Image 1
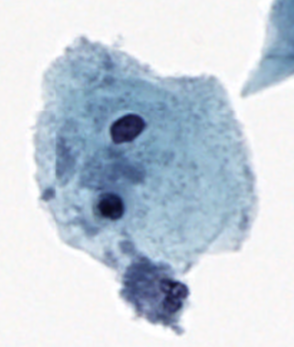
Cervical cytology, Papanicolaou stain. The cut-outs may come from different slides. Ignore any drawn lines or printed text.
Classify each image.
Interpretation: superficial squamous cell(s).
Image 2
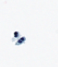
Neutrophil(s).
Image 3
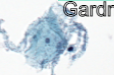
Interpretation: shift in flora suggestive of bacterial vaginosis.
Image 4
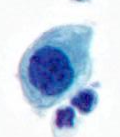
Read as ASC-H.
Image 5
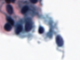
The finding here is endocervical cell(s).